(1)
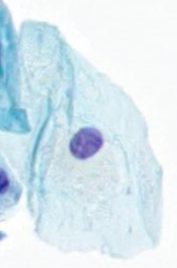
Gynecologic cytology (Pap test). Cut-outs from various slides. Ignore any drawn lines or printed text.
{"finding": "ASC-US", "category": "epithelial cell abnormality, squamous"}
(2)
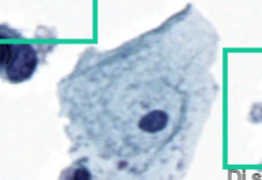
{"finding": "intermediate squamous cell(s)", "category": "normal cellular component"}
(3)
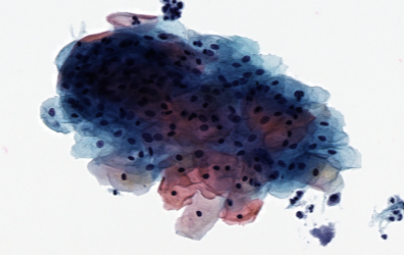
{"finding": "intermediate squamous cell(s)", "category": "normal cellular component"}
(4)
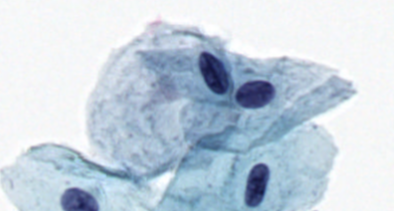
{"finding": "intermediate squamous cell(s)", "category": "normal cellular component"}
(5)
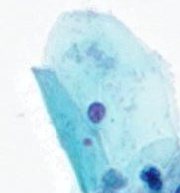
{"finding": "superficial squamous cell(s)", "category": "normal cellular component"}
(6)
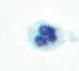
{"finding": "neutrophil(s)"}
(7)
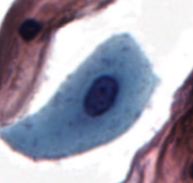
{"finding": "squamous metaplasia", "category": "non-neoplastic finding"}
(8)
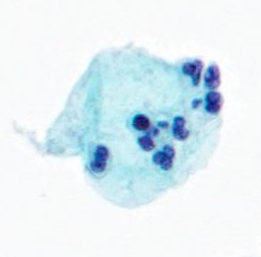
{"finding": "superficial squamous cell(s)", "category": "normal cellular component"}